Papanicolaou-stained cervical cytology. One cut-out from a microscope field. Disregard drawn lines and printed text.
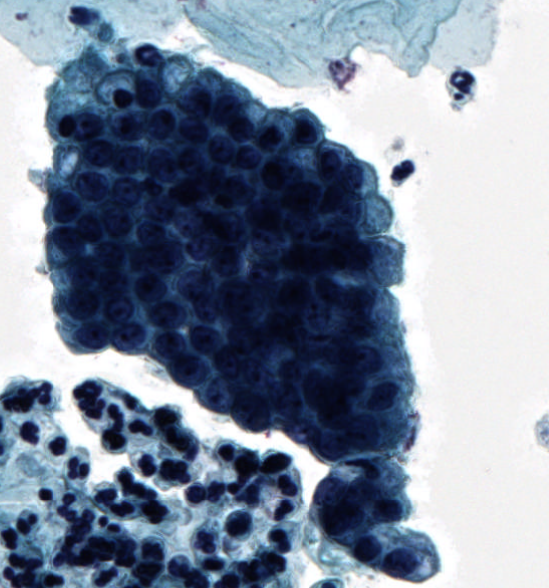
This shows endocervical glandular cell(s).